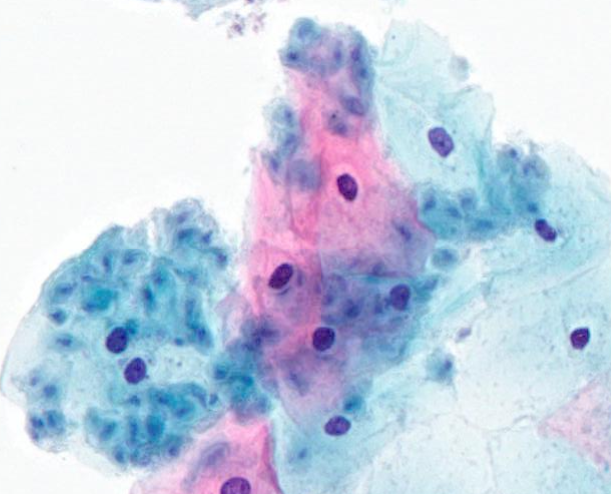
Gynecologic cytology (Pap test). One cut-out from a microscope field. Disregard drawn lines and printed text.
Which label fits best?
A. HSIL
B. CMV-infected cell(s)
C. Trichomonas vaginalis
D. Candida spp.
C. Trichomonas vaginalis